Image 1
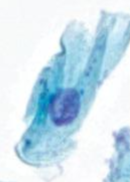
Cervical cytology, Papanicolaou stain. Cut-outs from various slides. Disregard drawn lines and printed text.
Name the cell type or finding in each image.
Read as ASC-US.
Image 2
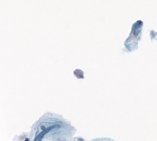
Seen here: Trichomonas vaginalis (category: organism).